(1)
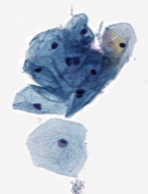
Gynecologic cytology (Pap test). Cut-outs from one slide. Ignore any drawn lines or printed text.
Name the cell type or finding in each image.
Interpretation: intermediate squamous cell(s).
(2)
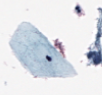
This shows intermediate squamous cell(s).
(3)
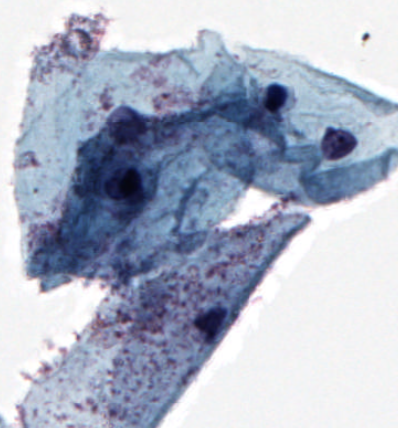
Intermediate squamous cell(s).
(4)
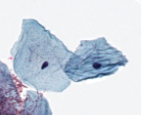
This shows intermediate squamous cell(s).
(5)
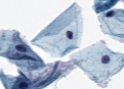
Seen here: intermediate squamous cell(s) (category: normal cellular component).